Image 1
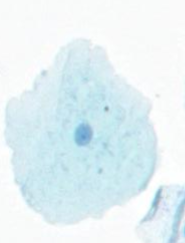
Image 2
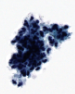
Cervical Pap test under the microscope.
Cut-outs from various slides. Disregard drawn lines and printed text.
{"image_1": "intermediate squamous cell(s)", "image_2": "HSIL"}